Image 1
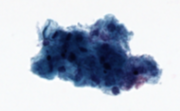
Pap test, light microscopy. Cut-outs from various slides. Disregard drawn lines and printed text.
Read as squamous cell(s) with repair.
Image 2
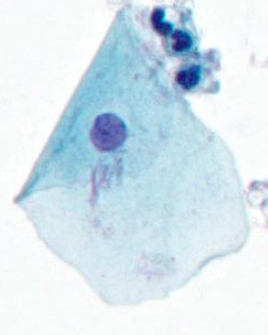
Seen here: intermediate squamous cell(s) (category: normal cellular component).
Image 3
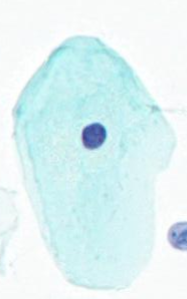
Superficial squamous cell(s). Category: normal cellular component.
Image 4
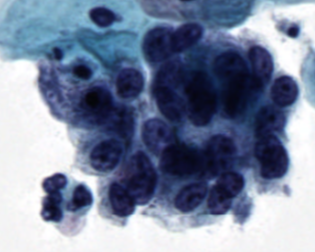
Interpretation: endocervical cell(s).